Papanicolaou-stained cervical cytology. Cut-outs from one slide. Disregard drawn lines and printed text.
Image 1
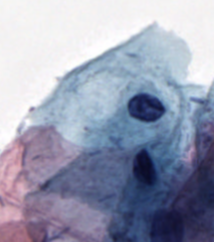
Intermediate squamous cell(s). Category: normal cellular component.
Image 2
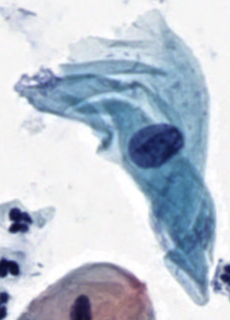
Seen here: intermediate squamous cell(s) (category: normal cellular component).
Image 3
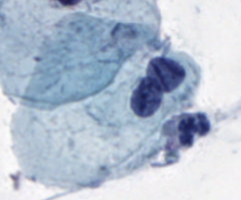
ASC-US.
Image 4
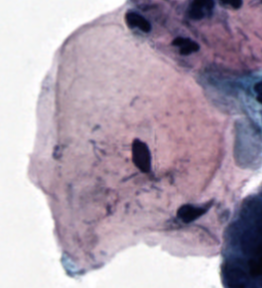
The finding here is superficial squamous cell(s).
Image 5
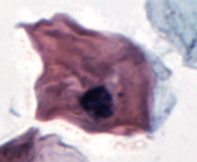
Seen here: superficial squamous cell(s) (category: normal cellular component).